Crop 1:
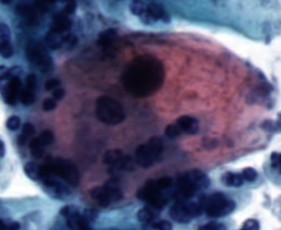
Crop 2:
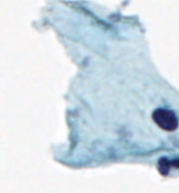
Cervical cytology, Papanicolaou stain.
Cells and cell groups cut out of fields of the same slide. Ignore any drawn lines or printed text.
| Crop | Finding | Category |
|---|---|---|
| 1 | Gardnerella vaginalis | organism |
| 2 | superficial squamous cell(s) | normal cellular component |